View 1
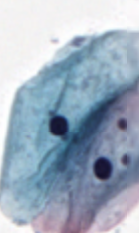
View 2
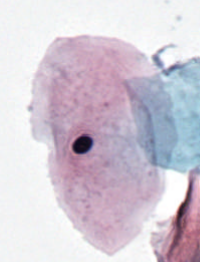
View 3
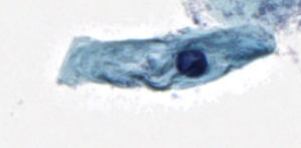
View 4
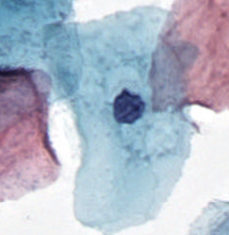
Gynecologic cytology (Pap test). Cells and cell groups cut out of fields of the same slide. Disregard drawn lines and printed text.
View 1: superficial squamous cell(s)
View 2: superficial squamous cell(s)
View 3: intermediate squamous cell(s)
View 4: intermediate squamous cell(s)